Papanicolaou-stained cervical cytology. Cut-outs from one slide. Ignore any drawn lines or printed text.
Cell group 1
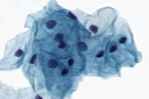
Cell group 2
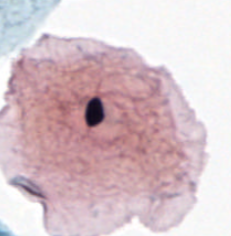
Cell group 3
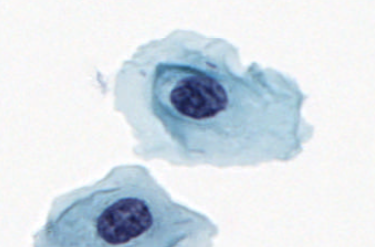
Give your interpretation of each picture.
Cell group 1: intermediate squamous cell(s)
Cell group 2: superficial squamous cell(s)
Cell group 3: LSIL